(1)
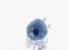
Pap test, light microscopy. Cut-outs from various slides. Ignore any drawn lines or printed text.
Finding: parabasal cell(s)
Category: normal cellular component
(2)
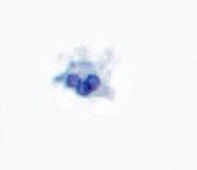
Finding: neutrophil(s)